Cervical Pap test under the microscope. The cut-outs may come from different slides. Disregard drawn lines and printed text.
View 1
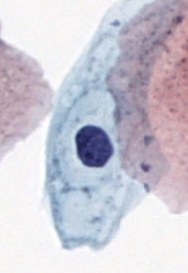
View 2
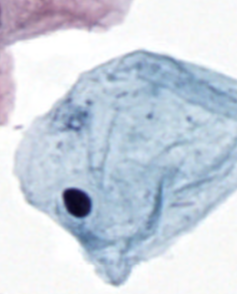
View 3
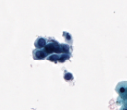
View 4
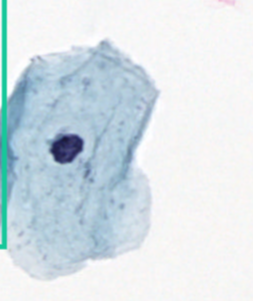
View 1: intermediate squamous cell(s)
View 2: superficial squamous cell(s)
View 3: atypical squamous cells, cannot exclude HSIL (ASC-H)
View 4: intermediate squamous cell(s)